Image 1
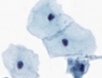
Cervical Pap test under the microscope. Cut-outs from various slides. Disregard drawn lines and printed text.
{"finding": "intermediate squamous cell(s)", "category": "normal cellular component"}
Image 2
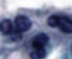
{"finding": "neutrophil(s)"}
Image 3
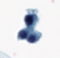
{"finding": "squamous metaplasia", "category": "non-neoplastic finding"}
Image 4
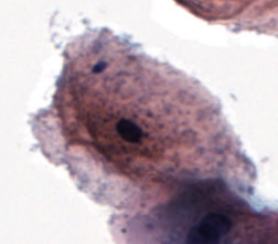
{"finding": "superficial squamous cell(s)", "category": "normal cellular component"}
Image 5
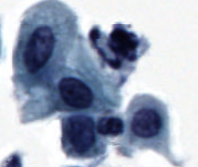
{"finding": "HSIL", "category": "epithelial cell abnormality, squamous"}
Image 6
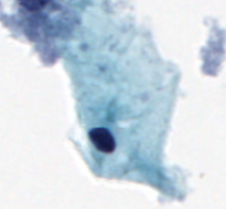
{"finding": "superficial squamous cell(s)", "category": "normal cellular component"}